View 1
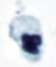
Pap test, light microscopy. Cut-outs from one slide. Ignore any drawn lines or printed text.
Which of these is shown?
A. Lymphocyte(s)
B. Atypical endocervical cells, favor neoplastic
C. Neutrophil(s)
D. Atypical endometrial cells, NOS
C. Neutrophil(s)
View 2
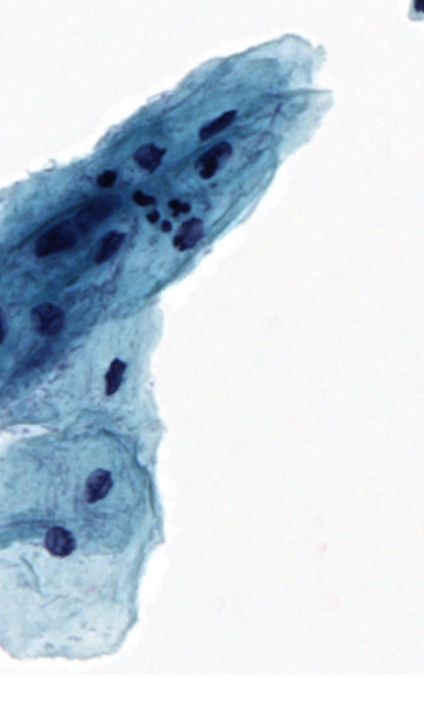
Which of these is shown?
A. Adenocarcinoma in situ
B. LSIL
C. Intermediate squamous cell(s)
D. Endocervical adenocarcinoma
C. Intermediate squamous cell(s)
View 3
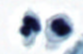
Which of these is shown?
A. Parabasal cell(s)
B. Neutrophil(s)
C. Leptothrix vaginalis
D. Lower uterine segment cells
B. Neutrophil(s)